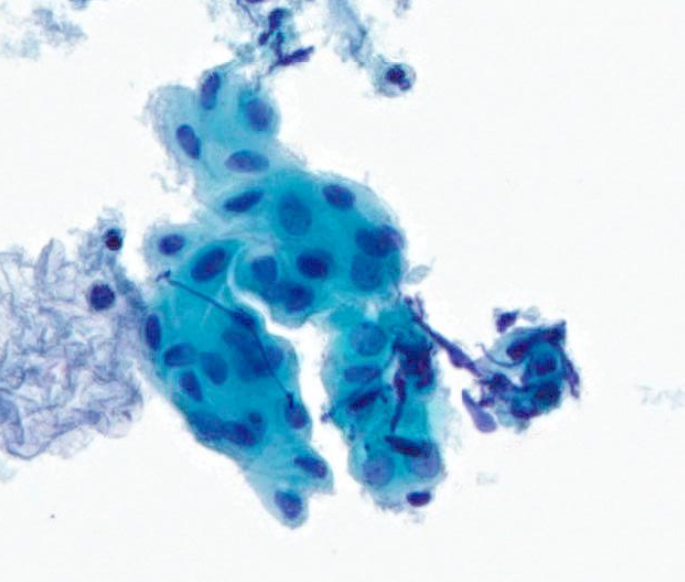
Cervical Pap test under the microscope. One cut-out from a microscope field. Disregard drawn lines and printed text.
Finding: parabasal cell(s)
Category: normal cellular component